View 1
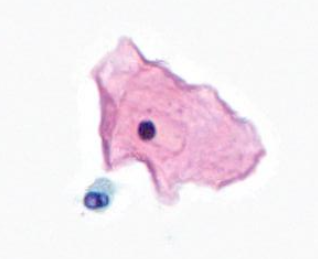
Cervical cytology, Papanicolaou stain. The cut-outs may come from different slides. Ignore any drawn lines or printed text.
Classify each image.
This shows superficial squamous cell(s).
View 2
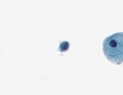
Trichomonas vaginalis.
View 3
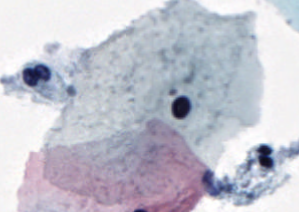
The finding here is superficial squamous cell(s).
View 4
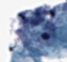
Seen here: shift in flora suggestive of bacterial vaginosis (category: organism).
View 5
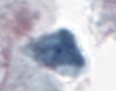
Interpretation: Trichomonas vaginalis.